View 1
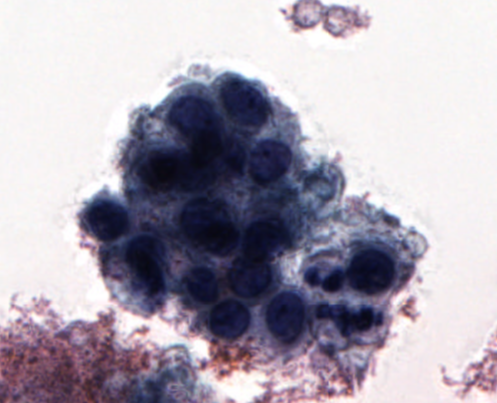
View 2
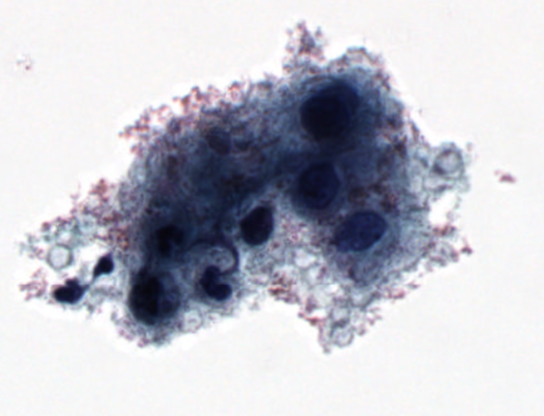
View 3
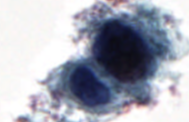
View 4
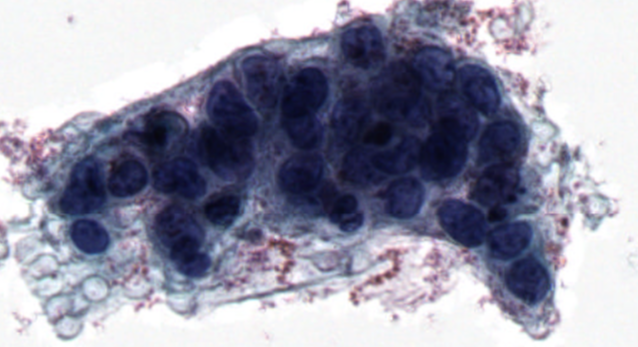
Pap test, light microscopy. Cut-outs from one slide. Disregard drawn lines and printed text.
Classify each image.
View 1: squamous cell carcinoma (SCC)
View 2: squamous cell carcinoma (SCC)
View 3: atypical squamous cells, cannot exclude HSIL (ASC-H)
View 4: squamous cell carcinoma (SCC)